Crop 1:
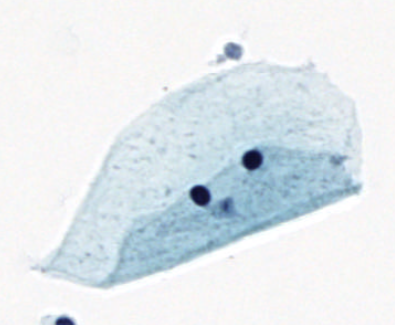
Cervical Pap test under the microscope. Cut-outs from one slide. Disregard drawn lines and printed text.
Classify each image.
Superficial squamous cell(s). Category: normal cellular component.
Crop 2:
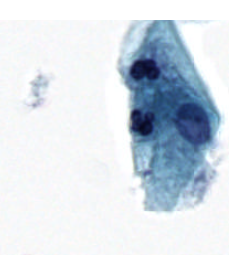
Intermediate squamous cell(s).
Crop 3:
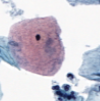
Gardnerella vaginalis (shift in flora suggestive of bacterial vaginosis).
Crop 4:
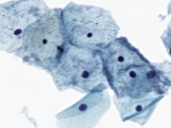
Gardnerella vaginalis (shift in flora suggestive of bacterial vaginosis).
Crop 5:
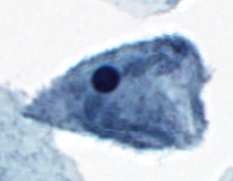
Read as Gardnerella vaginalis (shift in flora suggestive of bacterial vaginosis).
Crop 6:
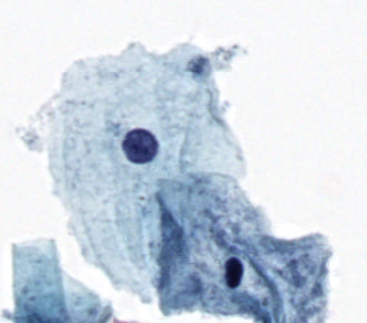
Interpretation: intermediate squamous cell(s).